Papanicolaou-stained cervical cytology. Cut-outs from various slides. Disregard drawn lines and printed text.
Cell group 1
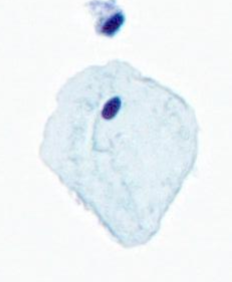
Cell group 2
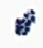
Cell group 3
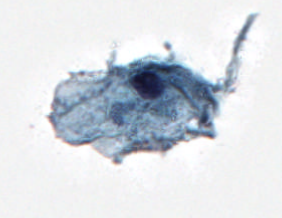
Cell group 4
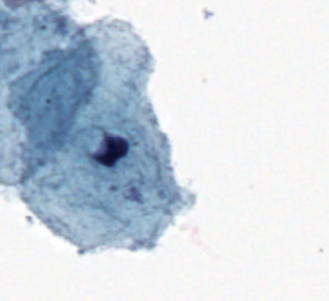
Cell group 1: superficial squamous cell(s)
Cell group 2: polymorphonuclear neutrophil(s)
Cell group 3: superficial squamous cell(s)
Cell group 4: superficial squamous cell(s)